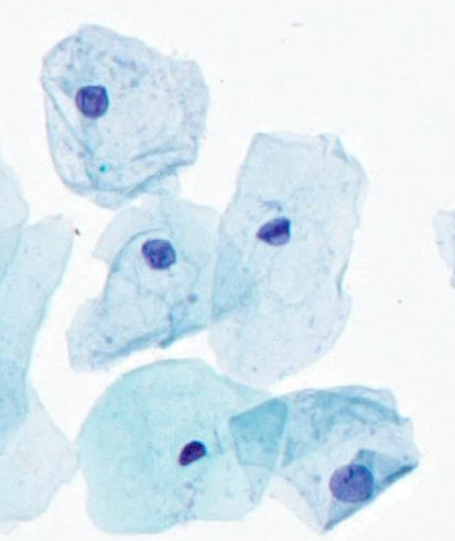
Pap test, light microscopy.
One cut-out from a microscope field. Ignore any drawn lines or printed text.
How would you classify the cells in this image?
Intermediate squamous cell(s). Category: normal cellular component.